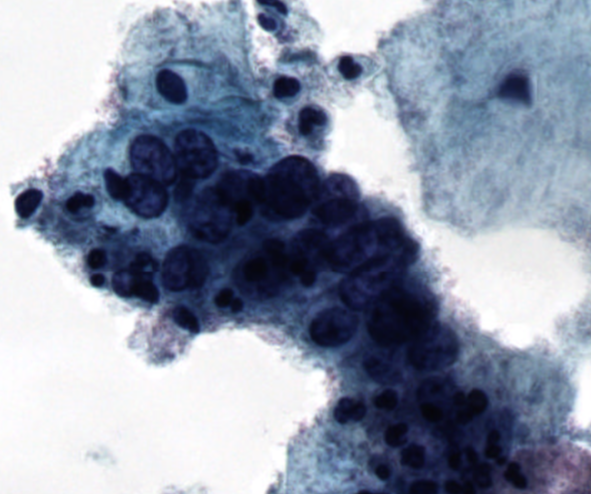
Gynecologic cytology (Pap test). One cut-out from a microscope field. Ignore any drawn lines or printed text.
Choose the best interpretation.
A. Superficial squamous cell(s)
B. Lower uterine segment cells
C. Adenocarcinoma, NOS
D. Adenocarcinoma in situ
D. Adenocarcinoma in situ